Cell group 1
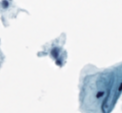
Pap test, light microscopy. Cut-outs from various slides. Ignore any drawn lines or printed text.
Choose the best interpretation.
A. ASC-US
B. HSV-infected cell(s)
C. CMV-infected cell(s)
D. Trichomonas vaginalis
D. Trichomonas vaginalis
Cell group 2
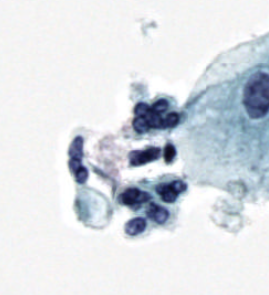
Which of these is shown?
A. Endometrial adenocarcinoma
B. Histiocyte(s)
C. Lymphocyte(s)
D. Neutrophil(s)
D. Neutrophil(s)
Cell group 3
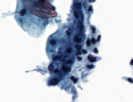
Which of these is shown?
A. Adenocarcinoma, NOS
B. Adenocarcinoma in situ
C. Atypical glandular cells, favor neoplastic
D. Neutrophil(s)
D. Neutrophil(s)